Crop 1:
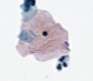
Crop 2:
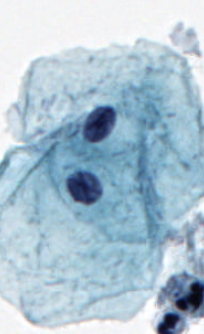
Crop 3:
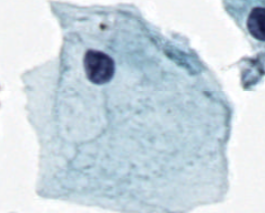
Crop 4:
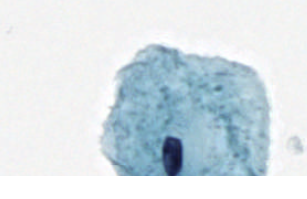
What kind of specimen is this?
Pap test, light microscopy.
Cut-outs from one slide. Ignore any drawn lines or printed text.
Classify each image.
Crop 1: superficial squamous cell(s)
Crop 2: intermediate squamous cell(s)
Crop 3: intermediate squamous cell(s)
Crop 4: intermediate squamous cell(s)